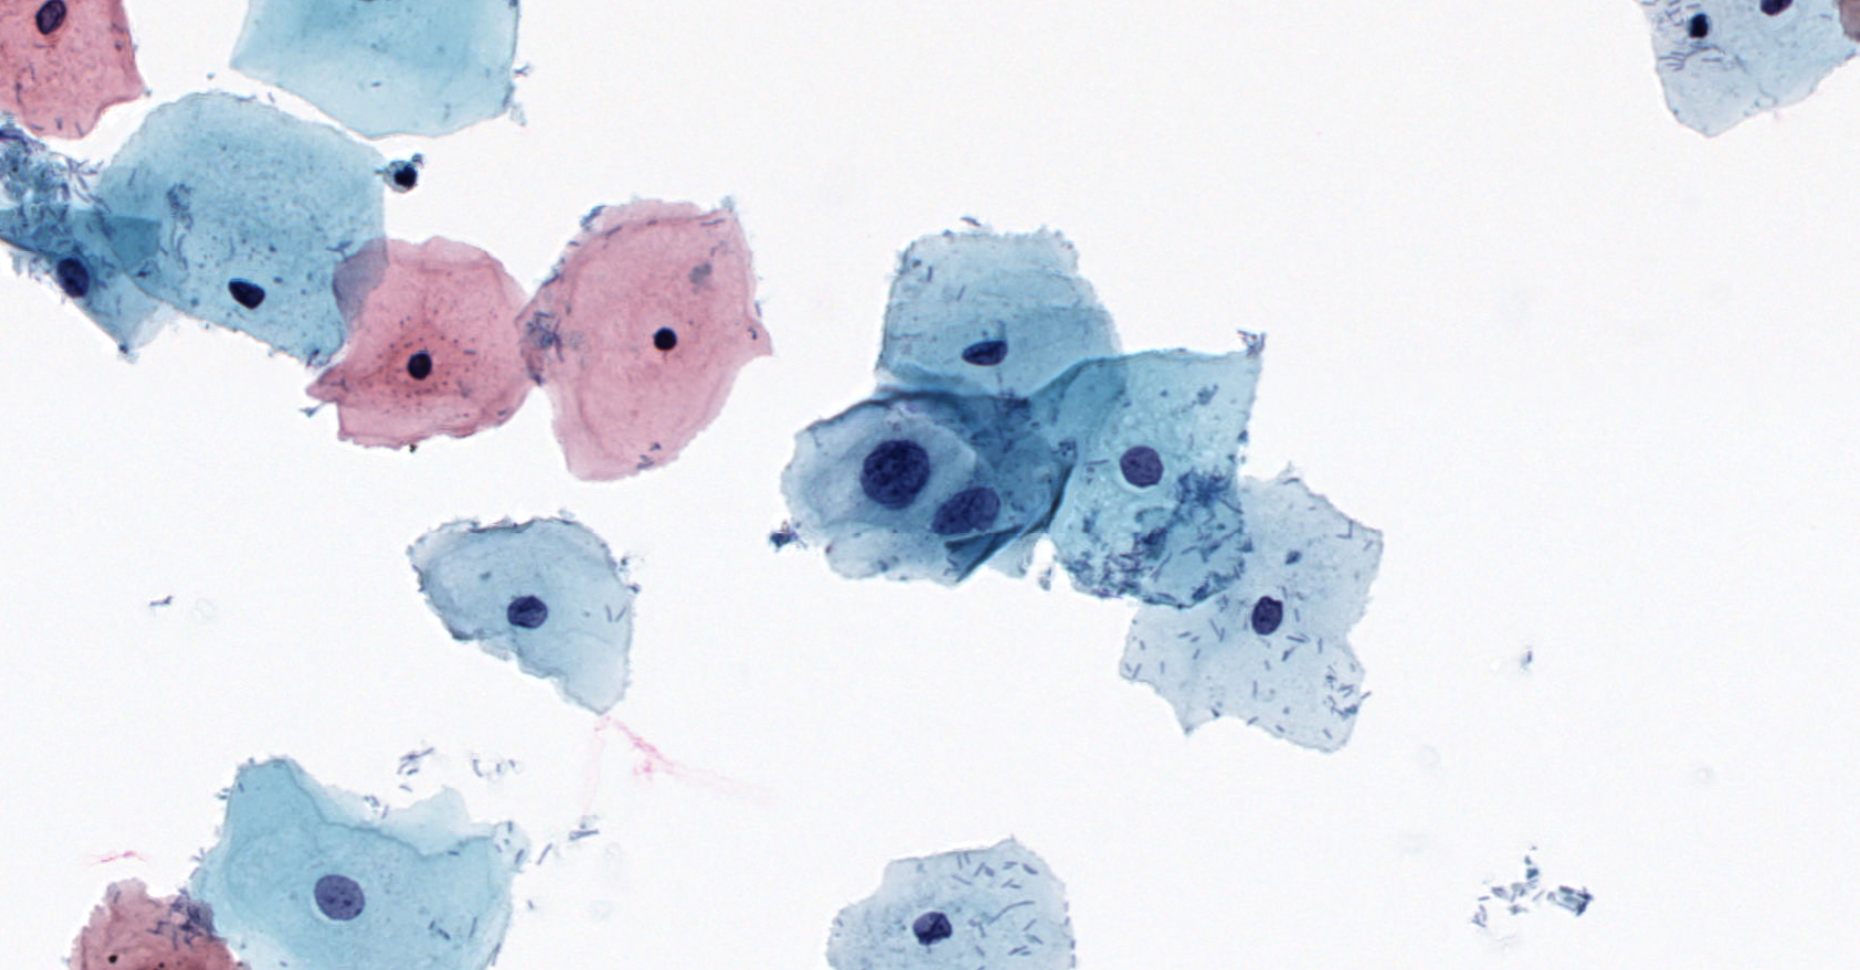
Papanicolaou-stained cervical cytology.
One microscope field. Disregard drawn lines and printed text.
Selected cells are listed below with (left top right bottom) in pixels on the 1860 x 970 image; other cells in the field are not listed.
1. Atypical squamous cells of undetermined significance (ASC-US): (706 272 1121 611)